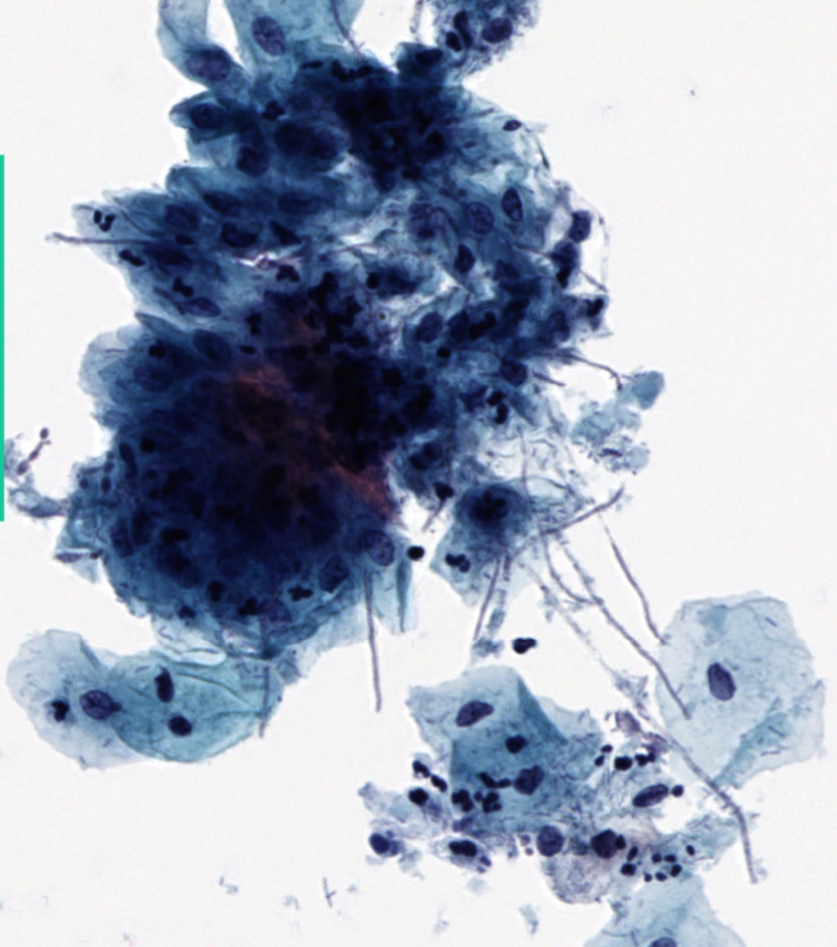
Gynecologic cytology (Pap test).
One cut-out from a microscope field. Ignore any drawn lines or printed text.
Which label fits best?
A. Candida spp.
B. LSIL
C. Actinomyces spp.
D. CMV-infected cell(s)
A. Candida spp.